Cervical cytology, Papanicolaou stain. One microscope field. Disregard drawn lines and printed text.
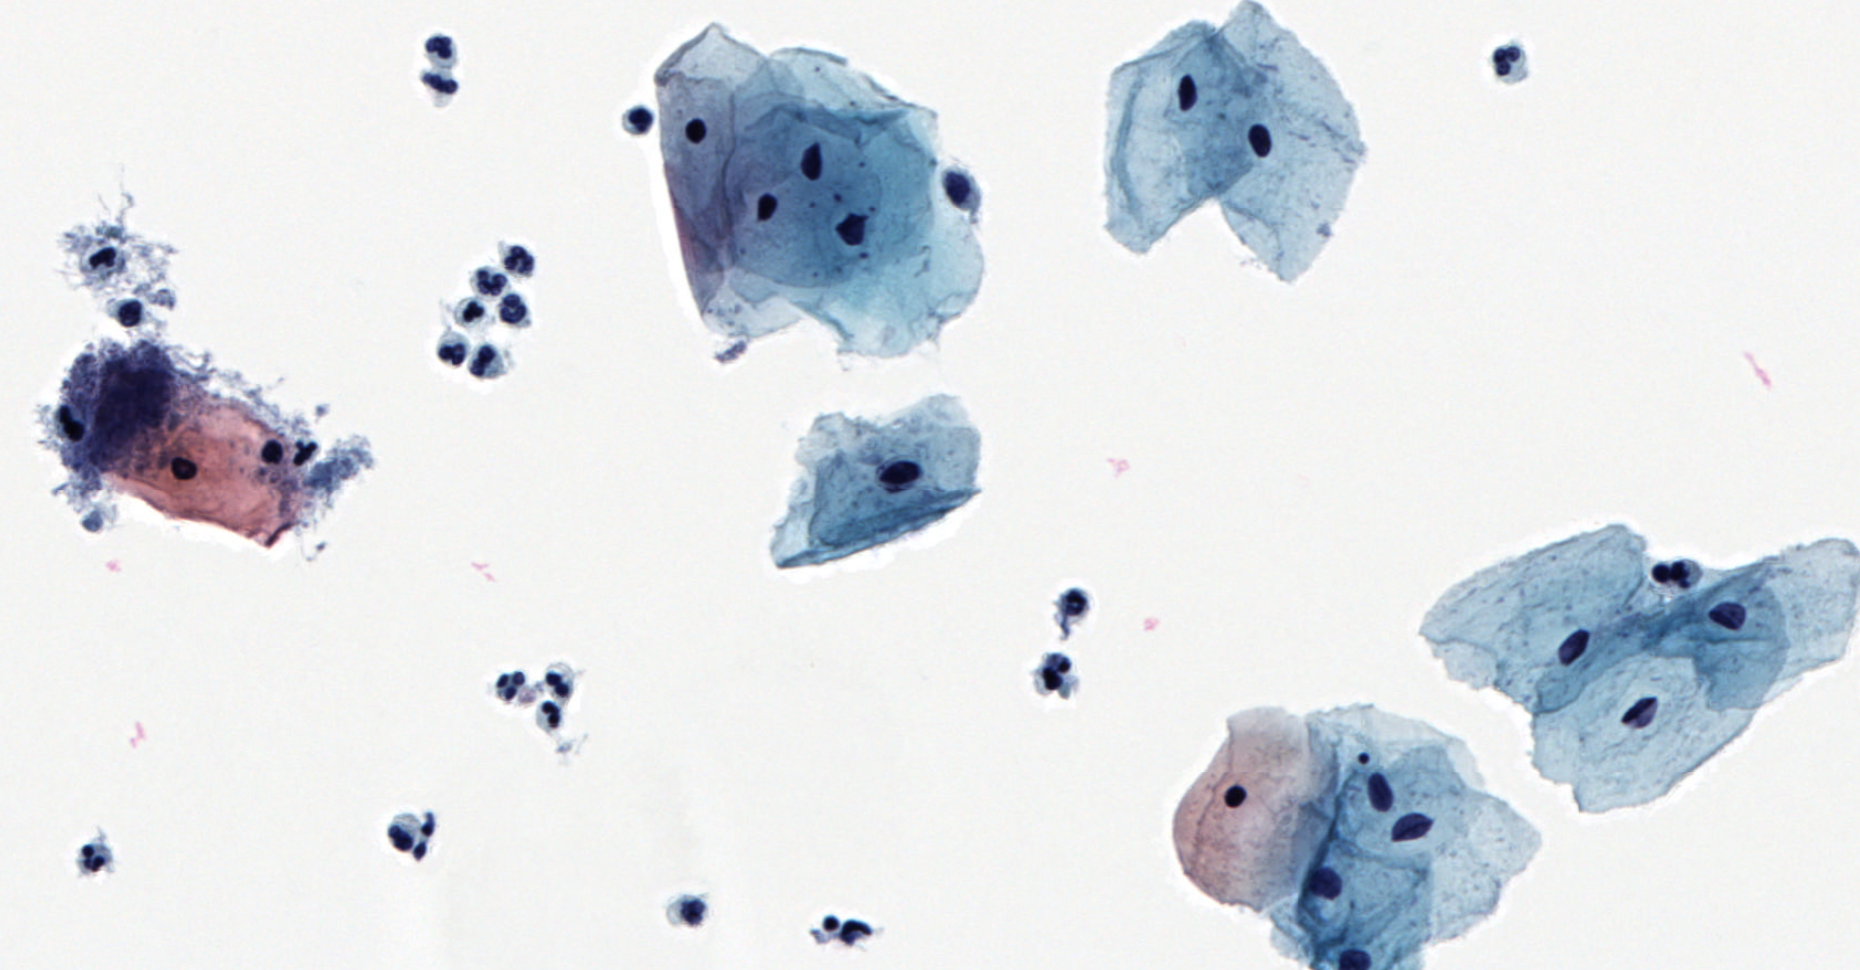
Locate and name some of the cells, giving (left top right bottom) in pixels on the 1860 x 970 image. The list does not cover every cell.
Intermediate squamous cell(s) at (591 43 927 325)
Intermediate squamous cell(s) at (730 372 1036 584)
Basal cell(s) at (934 138 996 234)
Intermediate squamous cell(s) at (1021 0 1490 307)
Intermediate squamous cell(s) at (1410 480 1820 842)